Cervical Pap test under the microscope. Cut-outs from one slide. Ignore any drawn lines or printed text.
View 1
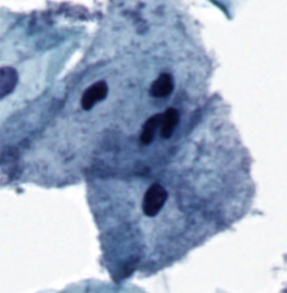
Seen here: Gardnerella vaginalis (shift in flora suggestive of bacterial vaginosis) (category: organism).
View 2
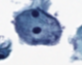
The finding here is Gardnerella vaginalis (shift in flora suggestive of bacterial vaginosis).
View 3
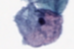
Interpretation: Gardnerella vaginalis (shift in flora suggestive of bacterial vaginosis).
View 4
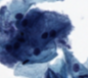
This shows Gardnerella vaginalis (shift in flora suggestive of bacterial vaginosis).
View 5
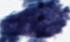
Gardnerella vaginalis (shift in flora suggestive of bacterial vaginosis).